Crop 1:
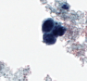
Gynecologic cytology (Pap test).
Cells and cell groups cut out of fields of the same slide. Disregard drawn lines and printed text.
{"finding": "HSIL", "category": "epithelial cell abnormality, squamous"}
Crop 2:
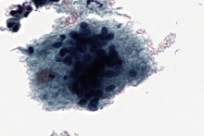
{"finding": "HSIL", "category": "epithelial cell abnormality, squamous"}
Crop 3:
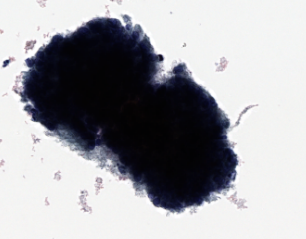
{"finding": "HSIL", "category": "epithelial cell abnormality, squamous"}